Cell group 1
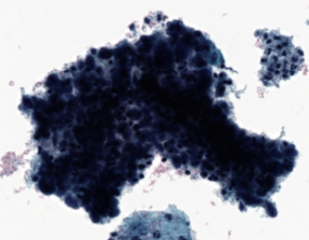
Pap test, light microscopy.
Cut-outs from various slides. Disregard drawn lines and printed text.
Interpretation: endometrial adenocarcinoma.
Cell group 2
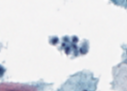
Trichomonas vaginalis. Category: organism.
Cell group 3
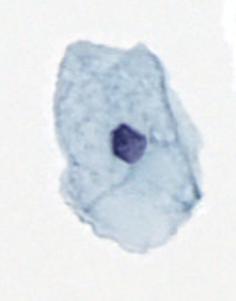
Intermediate squamous cell(s).
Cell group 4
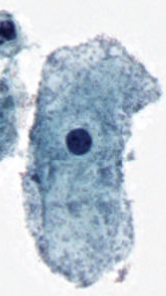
Superficial squamous cell(s). Category: normal cellular component.
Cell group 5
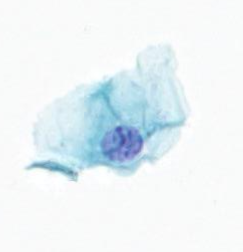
The finding here is intermediate squamous cell(s).